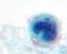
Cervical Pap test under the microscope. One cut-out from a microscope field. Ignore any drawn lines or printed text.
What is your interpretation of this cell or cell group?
This shows polymorphonuclear neutrophil(s).